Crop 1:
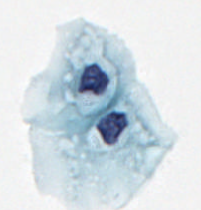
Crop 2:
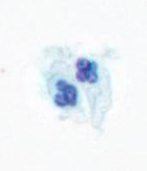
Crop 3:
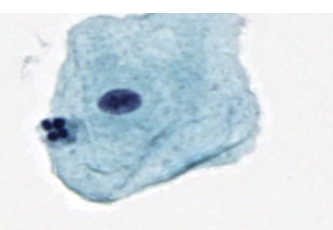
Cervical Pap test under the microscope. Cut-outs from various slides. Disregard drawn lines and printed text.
Crop 1: intermediate squamous cell(s)
Crop 2: neutrophil(s)
Crop 3: intermediate squamous cell(s)